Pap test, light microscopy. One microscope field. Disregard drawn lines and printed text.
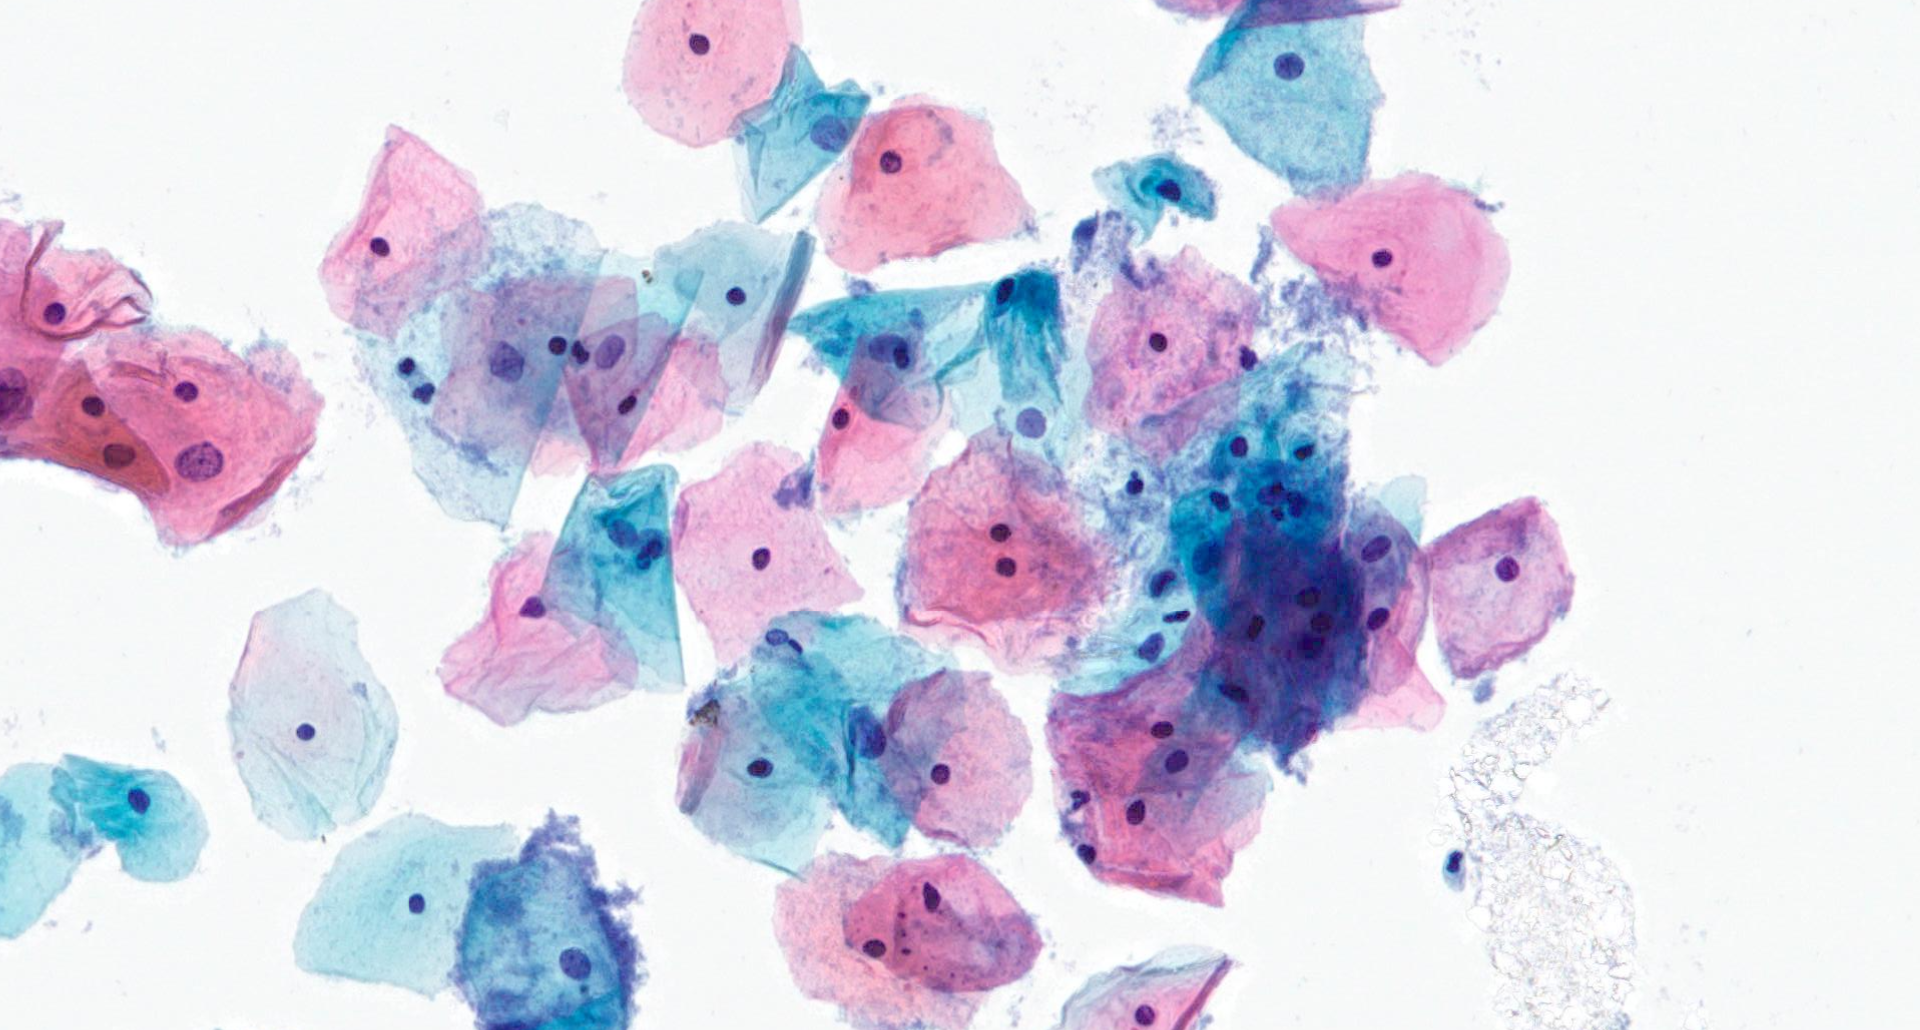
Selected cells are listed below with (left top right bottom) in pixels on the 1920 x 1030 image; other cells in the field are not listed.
Intermediate squamous cell(s) at (9 708 246 911)
Superficial squamous cell(s) at (31 297 347 579)
Superficial squamous cell(s) at (210 586 564 1030)
Intermediate squamous cell(s) at (313 189 625 545)
Superficial squamous cell(s) at (674 31 943 266)
Superficial squamous cell(s) at (717 579 1006 873)
Intermediate squamous cell(s) at (927 270 1139 516)
Superficial squamous cell(s) at (1261 121 1559 385)
Intermediate squamous cell(s) at (1392 453 1627 780)